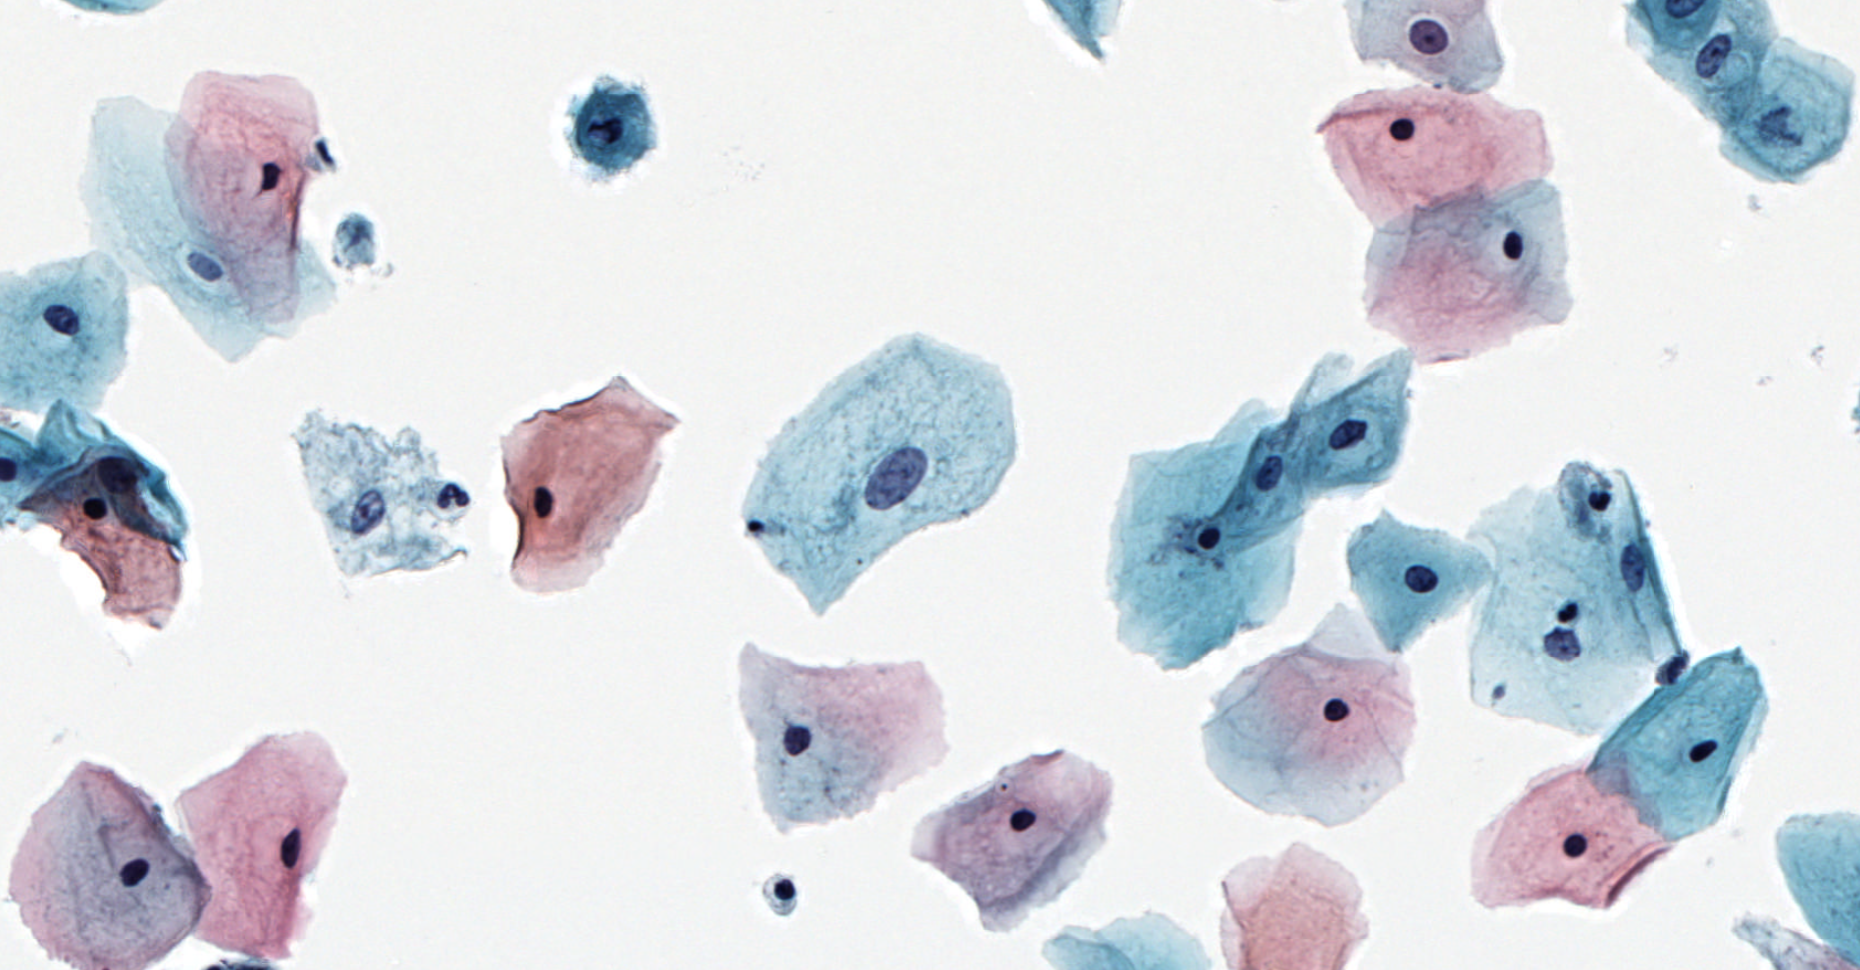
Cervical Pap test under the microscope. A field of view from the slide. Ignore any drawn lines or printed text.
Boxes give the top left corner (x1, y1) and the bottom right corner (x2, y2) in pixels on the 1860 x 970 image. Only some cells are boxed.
- x1=111, y1=694, x2=414, y2=948: superficial squamous cell(s)
- x1=142, y1=70, x2=425, y2=332: superficial squamous cell(s)
- x1=455, y1=368, x2=681, y2=597: superficial squamous cell(s)
- x1=685, y1=323, x2=1061, y2=620: intermediate squamous cell(s)
- x1=878, y1=733, x2=1190, y2=970: superficial squamous cell(s)
- x1=1339, y1=167, x2=1681, y2=396: superficial squamous cell(s)
- x1=1439, y1=497, x2=1735, y2=740: intermediate squamous cell(s)